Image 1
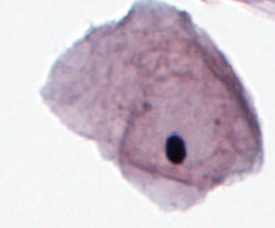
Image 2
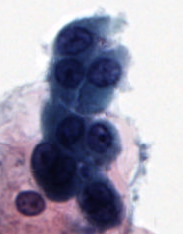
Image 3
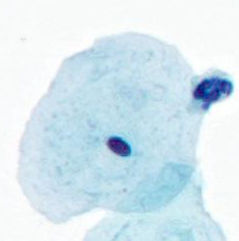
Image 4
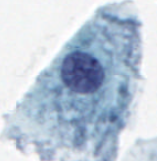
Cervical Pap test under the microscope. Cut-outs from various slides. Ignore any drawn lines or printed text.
Image 1: superficial squamous cell(s)
Image 2: endocervical cell(s)
Image 3: superficial squamous cell(s)
Image 4: intermediate squamous cell(s)